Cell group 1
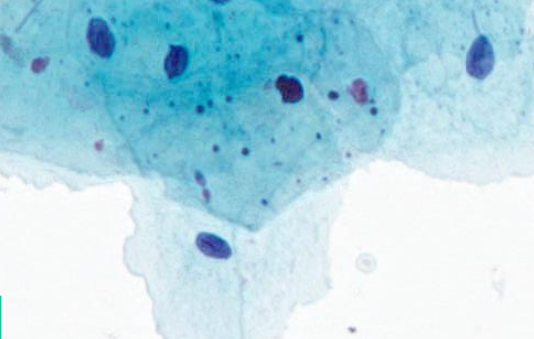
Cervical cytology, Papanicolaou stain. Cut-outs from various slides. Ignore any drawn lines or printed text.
Read as intermediate squamous cell(s).
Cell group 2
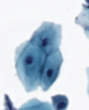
Intermediate squamous cell(s). Category: normal cellular component.
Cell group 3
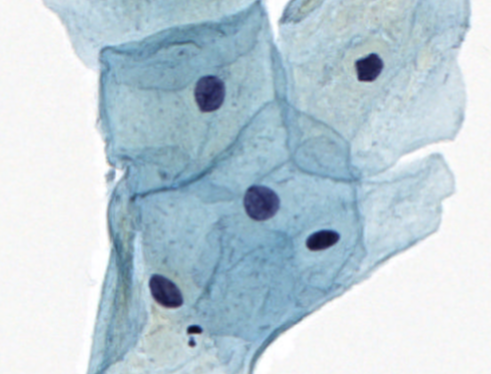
Intermediate squamous cell(s).